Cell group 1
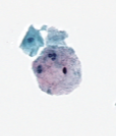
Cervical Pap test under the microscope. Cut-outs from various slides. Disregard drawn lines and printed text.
Interpretation: superficial squamous cell(s).
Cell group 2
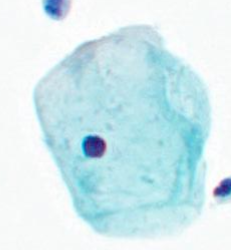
Seen here: superficial squamous cell(s) (category: normal cellular component).
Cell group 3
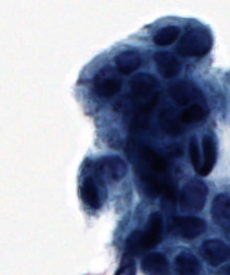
This shows endocervical glandular cell(s).
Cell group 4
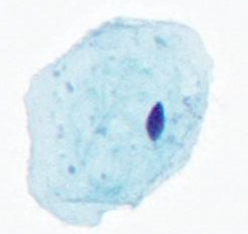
Interpretation: superficial squamous cell(s).
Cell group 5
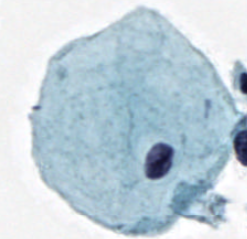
Intermediate squamous cell(s). Category: normal cellular component.
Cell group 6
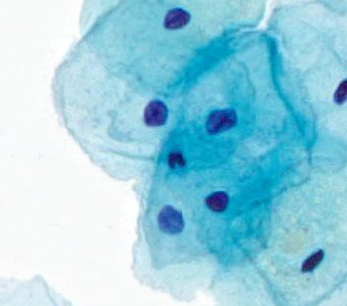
Intermediate squamous cell(s).